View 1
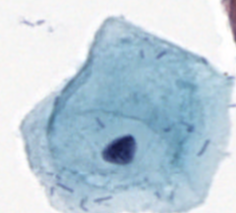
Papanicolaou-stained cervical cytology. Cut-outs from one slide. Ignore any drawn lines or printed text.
The finding here is intermediate squamous cell(s).
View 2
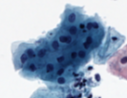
Interpretation: squamous metaplasia.
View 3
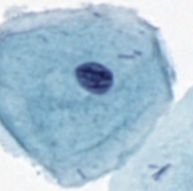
This shows intermediate squamous cell(s).
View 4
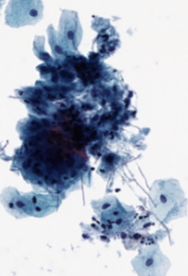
Interpretation: fungal organisms morphologically consistent with Candida spp.
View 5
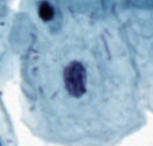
Intermediate squamous cell(s).